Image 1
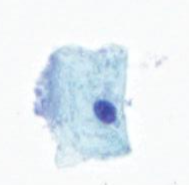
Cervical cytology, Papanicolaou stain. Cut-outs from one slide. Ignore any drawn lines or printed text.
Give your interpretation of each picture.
Gardnerella vaginalis.
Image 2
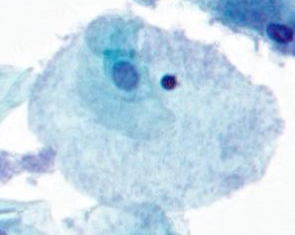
Interpretation: Gardnerella vaginalis.
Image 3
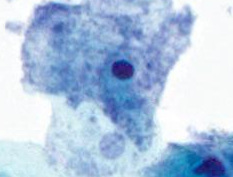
Read as Gardnerella vaginalis.